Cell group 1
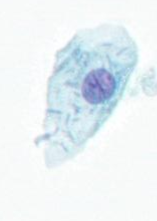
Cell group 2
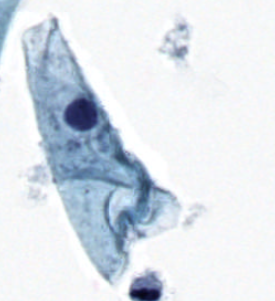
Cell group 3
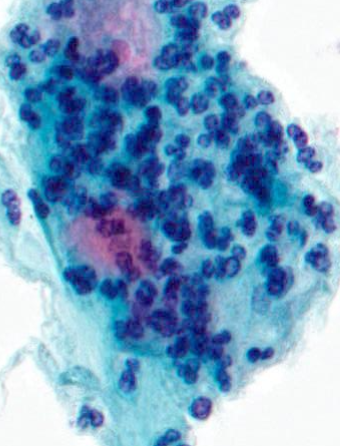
Gynecologic cytology (Pap test).
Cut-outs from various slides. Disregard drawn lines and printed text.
Cell group 1: intermediate squamous cell(s)
Cell group 2: intermediate squamous cell(s)
Cell group 3: polymorphonuclear neutrophil(s)